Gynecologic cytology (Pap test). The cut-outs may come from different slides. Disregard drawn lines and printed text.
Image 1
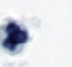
{"finding": "neutrophil(s)"}
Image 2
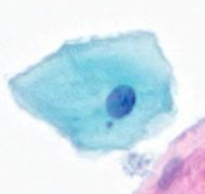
{"finding": "intermediate squamous cell(s)", "category": "normal cellular component"}
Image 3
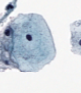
{"finding": "superficial squamous cell(s)", "category": "normal cellular component"}
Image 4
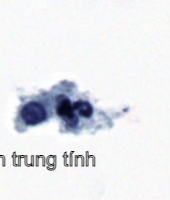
{"finding": "neutrophil(s)"}
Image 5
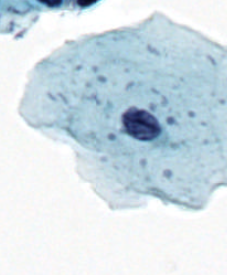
{"finding": "intermediate squamous cell(s)", "category": "normal cellular component"}
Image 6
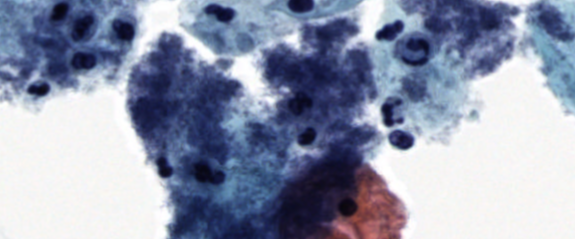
{"finding": "Gardnerella vaginalis", "category": "organism"}
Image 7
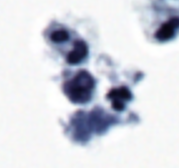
{"finding": "neutrophil(s)"}
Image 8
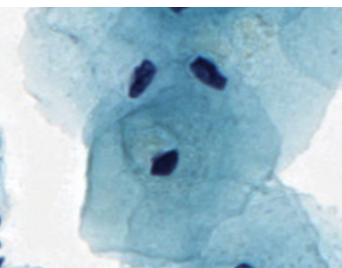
{"finding": "superficial squamous cell(s)", "category": "normal cellular component"}